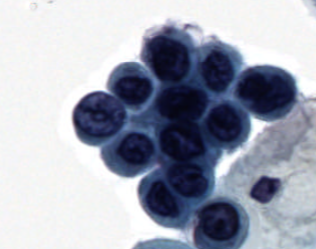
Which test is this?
Cervical cytology, Papanicolaou stain.
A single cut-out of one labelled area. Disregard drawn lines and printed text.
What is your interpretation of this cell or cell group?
HSIL.